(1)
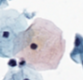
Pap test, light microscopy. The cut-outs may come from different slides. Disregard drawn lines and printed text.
Finding: superficial squamous cell(s)
Category: normal cellular component
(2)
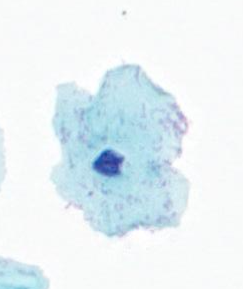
Finding: intermediate squamous cell(s)
Category: normal cellular component
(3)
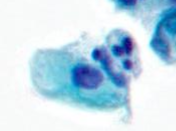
Finding: squamous metaplasia
Category: non-neoplastic finding
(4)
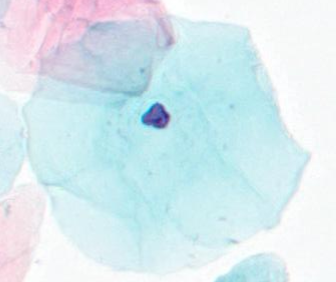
Finding: intermediate squamous cell(s)
Category: normal cellular component
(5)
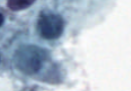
Finding: Trichomonas vaginalis
Category: organism